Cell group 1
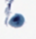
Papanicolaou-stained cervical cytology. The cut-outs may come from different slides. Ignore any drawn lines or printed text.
Finding: squamous metaplasia
Category: non-neoplastic finding
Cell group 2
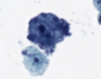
Finding: shift in flora suggestive of bacterial vaginosis
Category: organism
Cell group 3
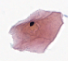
Finding: superficial squamous cell(s)
Category: normal cellular component
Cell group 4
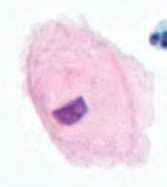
Finding: superficial squamous cell(s)
Category: normal cellular component
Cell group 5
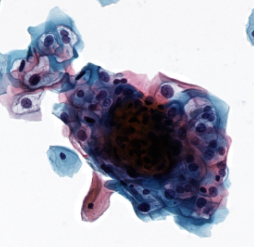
Finding: LSIL
Category: epithelial cell abnormality, squamous